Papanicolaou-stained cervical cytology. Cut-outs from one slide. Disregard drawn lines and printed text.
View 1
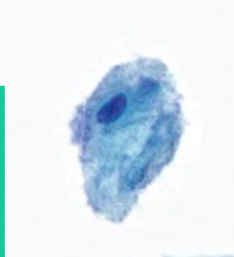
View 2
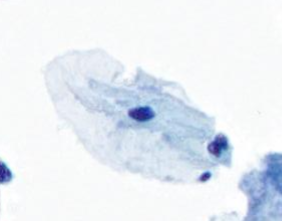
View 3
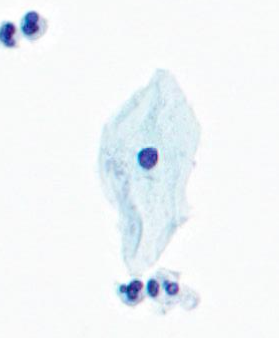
View 1: Gardnerella vaginalis (shift in flora suggestive of bacterial vaginosis)
View 2: superficial squamous cell(s)
View 3: superficial squamous cell(s)